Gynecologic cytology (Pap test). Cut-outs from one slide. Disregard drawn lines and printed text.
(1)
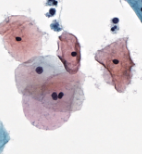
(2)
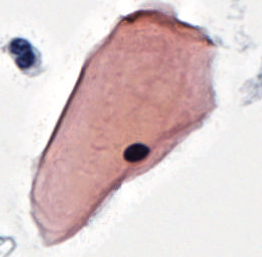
Image 1: superficial squamous cell(s)
Image 2: superficial squamous cell(s)